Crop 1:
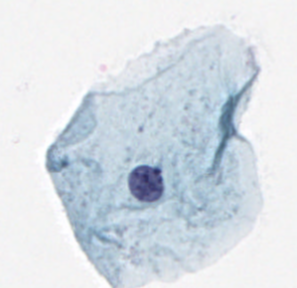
Papanicolaou-stained cervical cytology.
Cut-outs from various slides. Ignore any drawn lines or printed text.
This shows intermediate squamous cell(s).
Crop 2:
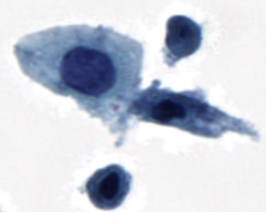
Read as atypical squamous cells, cannot exclude HSIL (ASC-H).
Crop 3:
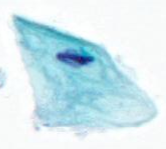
The finding here is intermediate squamous cell(s).